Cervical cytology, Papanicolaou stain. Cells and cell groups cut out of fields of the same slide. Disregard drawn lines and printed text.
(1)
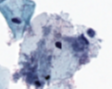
Interpretation: Gardnerella vaginalis (shift in flora suggestive of bacterial vaginosis).
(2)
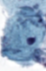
The finding here is Gardnerella vaginalis (shift in flora suggestive of bacterial vaginosis).
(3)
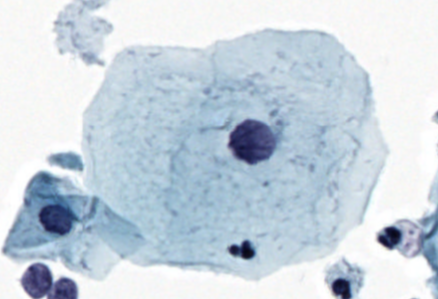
Interpretation: intermediate squamous cell(s).
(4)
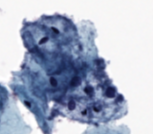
Seen here: Gardnerella vaginalis (shift in flora suggestive of bacterial vaginosis) (category: organism).
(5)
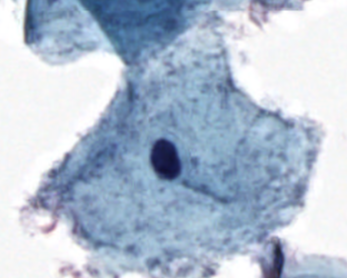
Read as superficial squamous cell(s).